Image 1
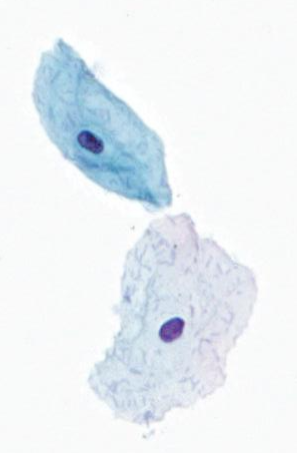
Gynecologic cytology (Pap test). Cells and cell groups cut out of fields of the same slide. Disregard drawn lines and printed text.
Interpretation: intermediate squamous cell(s).
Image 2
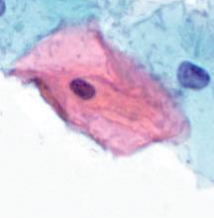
Seen here: superficial squamous cell(s) (category: normal cellular component).
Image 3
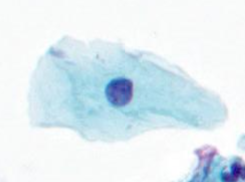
Seen here: intermediate squamous cell(s) (category: normal cellular component).
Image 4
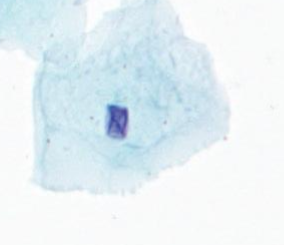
Read as intermediate squamous cell(s).
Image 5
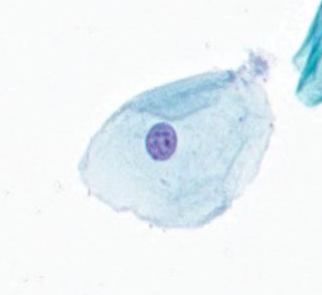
Interpretation: intermediate squamous cell(s).
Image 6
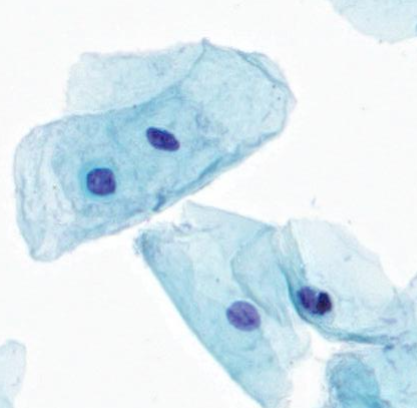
Intermediate squamous cell(s).